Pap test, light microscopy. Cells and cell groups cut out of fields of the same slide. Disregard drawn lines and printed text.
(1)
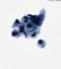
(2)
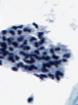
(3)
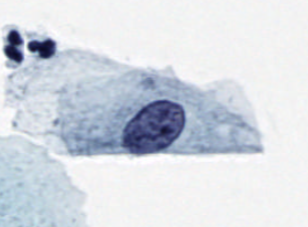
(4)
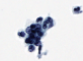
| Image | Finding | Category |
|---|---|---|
| 1 | neutrophil(s) | - |
| 2 | neutrophil(s) | - |
| 3 | atypical squamous cells of undetermined significance (ASC-US) | epithelial cell abnormality, squamous |
| 4 | neutrophil(s) | - |